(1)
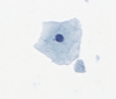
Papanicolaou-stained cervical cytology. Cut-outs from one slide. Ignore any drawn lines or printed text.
Seen here: intermediate squamous cell(s) (category: normal cellular component).
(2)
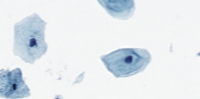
Read as intermediate squamous cell(s).
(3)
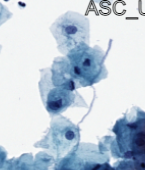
This shows fungal organisms morphologically consistent with Candida spp.
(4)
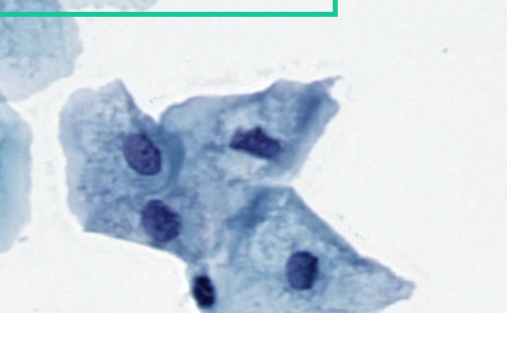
Intermediate squamous cell(s).
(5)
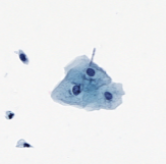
Read as intermediate squamous cell(s).